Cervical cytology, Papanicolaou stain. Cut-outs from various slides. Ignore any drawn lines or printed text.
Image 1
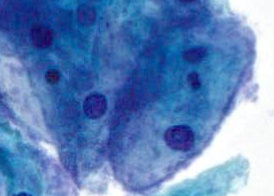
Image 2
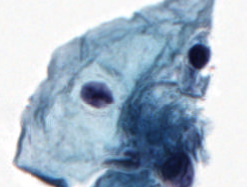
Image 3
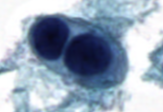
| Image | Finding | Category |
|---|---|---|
| 1 | shift in flora suggestive of bacterial vaginosis | organism |
| 2 | intermediate squamous cell(s) | normal cellular component |
| 3 | adenocarcinoma, not otherwise specified | epithelial cell abnormality, glandular |